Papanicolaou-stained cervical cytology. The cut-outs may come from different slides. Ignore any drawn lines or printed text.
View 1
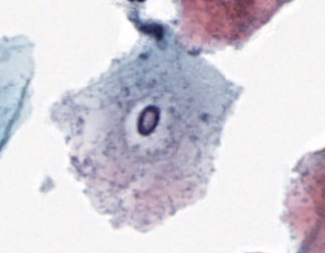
{"finding": "squamous cell(s) with a perinuclear halo"}
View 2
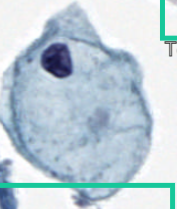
{"finding": "ASC-US", "category": "epithelial cell abnormality, squamous"}
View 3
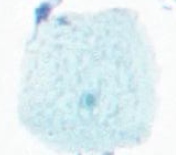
{"finding": "superficial squamous cell(s)", "category": "normal cellular component"}
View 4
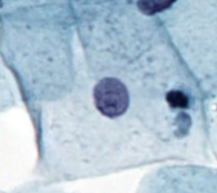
{"finding": "intermediate squamous cell(s)", "category": "normal cellular component"}
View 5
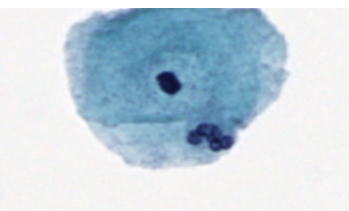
{"finding": "superficial squamous cell(s)", "category": "normal cellular component"}
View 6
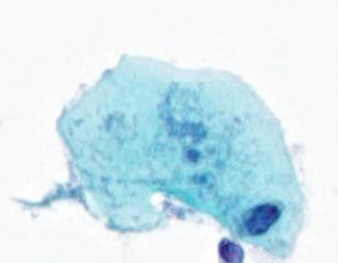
{"finding": "superficial squamous cell(s)", "category": "normal cellular component"}